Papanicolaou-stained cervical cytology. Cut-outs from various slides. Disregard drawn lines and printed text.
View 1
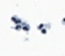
The finding here is polymorphonuclear neutrophil(s).
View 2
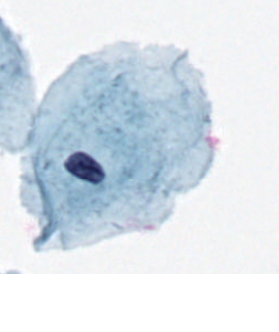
Interpretation: intermediate squamous cell(s).
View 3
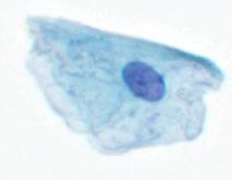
Intermediate squamous cell(s).